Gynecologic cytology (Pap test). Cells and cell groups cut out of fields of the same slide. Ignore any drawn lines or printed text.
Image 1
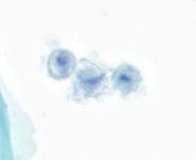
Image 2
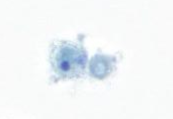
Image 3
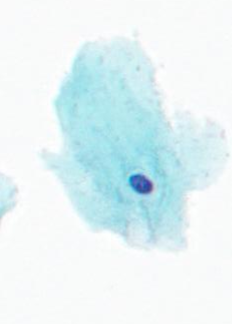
{"image_1": "Trichomonas vaginalis", "image_2": "Trichomonas vaginalis", "image_3": "superficial squamous cell(s)"}